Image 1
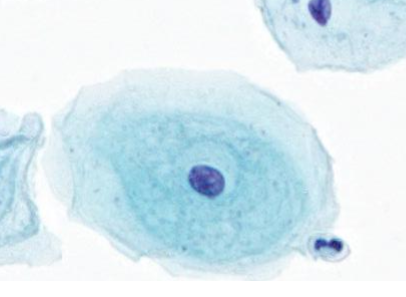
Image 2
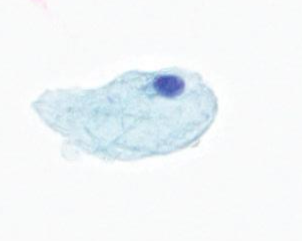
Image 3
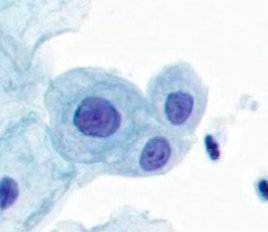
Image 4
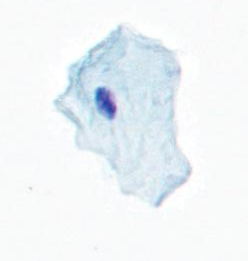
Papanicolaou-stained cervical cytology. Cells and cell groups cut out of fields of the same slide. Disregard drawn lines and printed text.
Image 1: intermediate squamous cell(s)
Image 2: intermediate squamous cell(s)
Image 3: ASC-H
Image 4: superficial squamous cell(s)